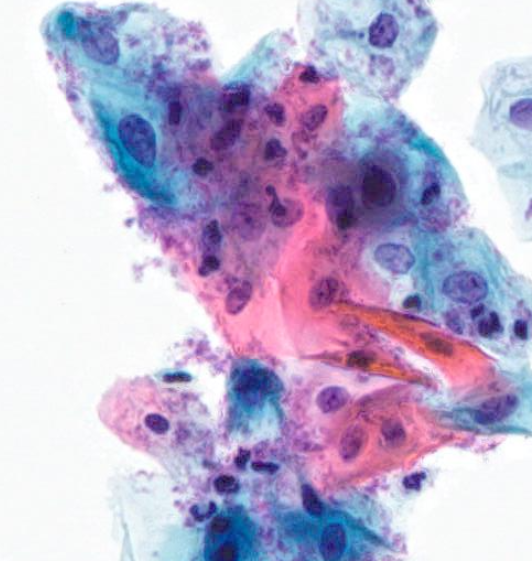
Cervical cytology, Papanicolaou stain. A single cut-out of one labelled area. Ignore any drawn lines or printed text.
Seen here: keratotic change (category: non-neoplastic finding).